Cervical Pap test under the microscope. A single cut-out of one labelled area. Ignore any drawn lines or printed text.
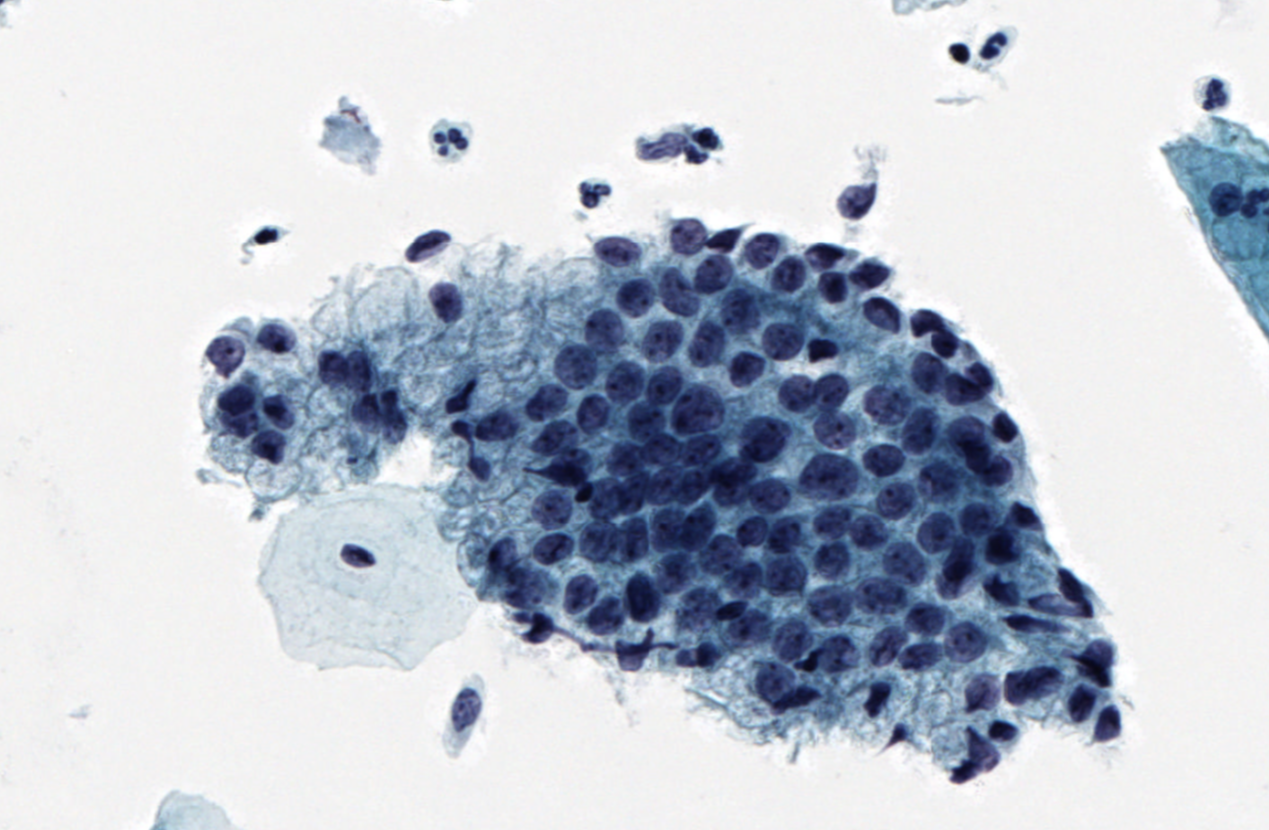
Read as endocervical cell(s).